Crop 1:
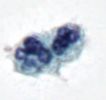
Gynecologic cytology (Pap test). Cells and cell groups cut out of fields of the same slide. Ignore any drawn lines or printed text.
Finding: neutrophil(s)
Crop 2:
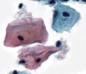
Finding: superficial squamous cell(s)
Category: normal cellular component
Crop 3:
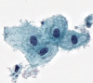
Finding: intermediate squamous cell(s)
Category: normal cellular component
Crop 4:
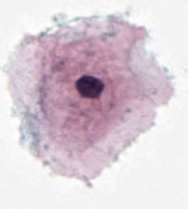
Finding: superficial squamous cell(s)
Category: normal cellular component
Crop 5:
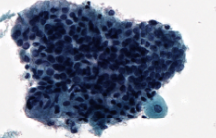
Finding: endocervical cell(s)
Category: normal cellular component
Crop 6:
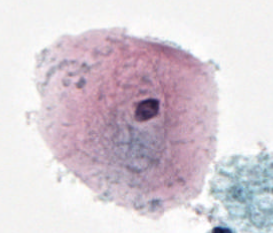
Finding: superficial squamous cell(s)
Category: normal cellular component
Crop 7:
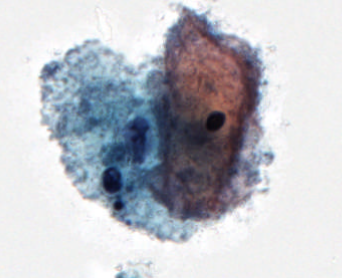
Finding: superficial squamous cell(s)
Category: normal cellular component
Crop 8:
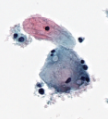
Finding: superficial squamous cell(s)
Category: normal cellular component